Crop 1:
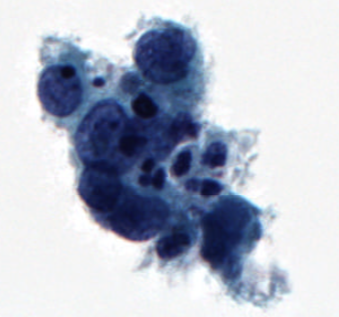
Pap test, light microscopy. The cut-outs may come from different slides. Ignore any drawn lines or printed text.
Seen here: atypical squamous cells, cannot exclude HSIL (ASC-H) (category: epithelial cell abnormality, squamous).
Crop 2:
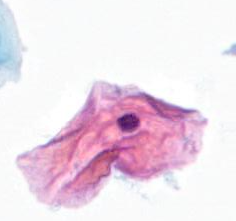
Read as superficial squamous cell(s).
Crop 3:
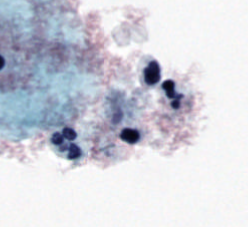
Interpretation: Trichomonas vaginalis.
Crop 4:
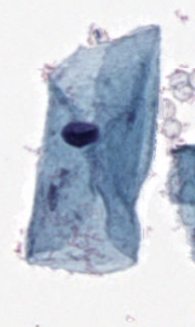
Interpretation: intermediate squamous cell(s).
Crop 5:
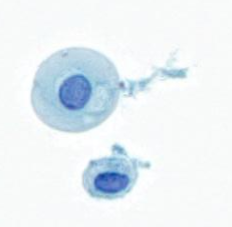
Seen here: parabasal cell(s) (category: normal cellular component).
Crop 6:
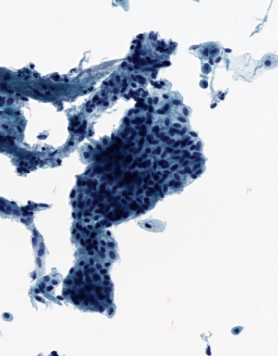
Interpretation: parabasal cell(s).